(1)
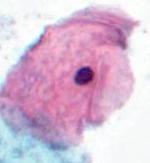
Pap test, light microscopy.
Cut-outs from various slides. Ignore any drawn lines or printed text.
{"finding": "superficial squamous cell(s)", "category": "normal cellular component"}
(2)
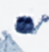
{"finding": "endocervical cell(s)", "category": "normal cellular component"}
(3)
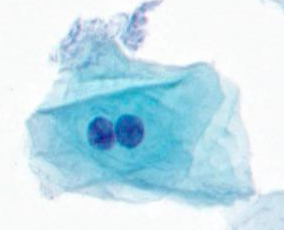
{"finding": "intermediate squamous cell(s)", "category": "normal cellular component"}
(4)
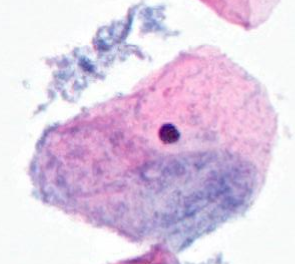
{"finding": "Gardnerella vaginalis", "category": "organism"}
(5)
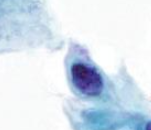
{"finding": "LSIL", "category": "epithelial cell abnormality, squamous"}